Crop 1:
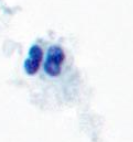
Pap test, light microscopy.
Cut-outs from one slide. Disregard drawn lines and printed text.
This shows polymorphonuclear neutrophil(s).
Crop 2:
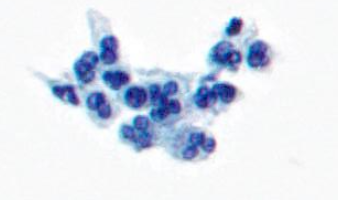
Read as polymorphonuclear neutrophil(s).
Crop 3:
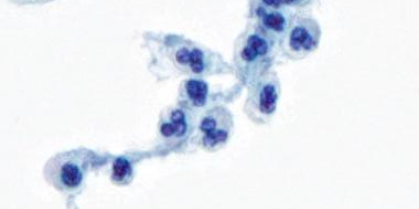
Read as polymorphonuclear neutrophil(s).